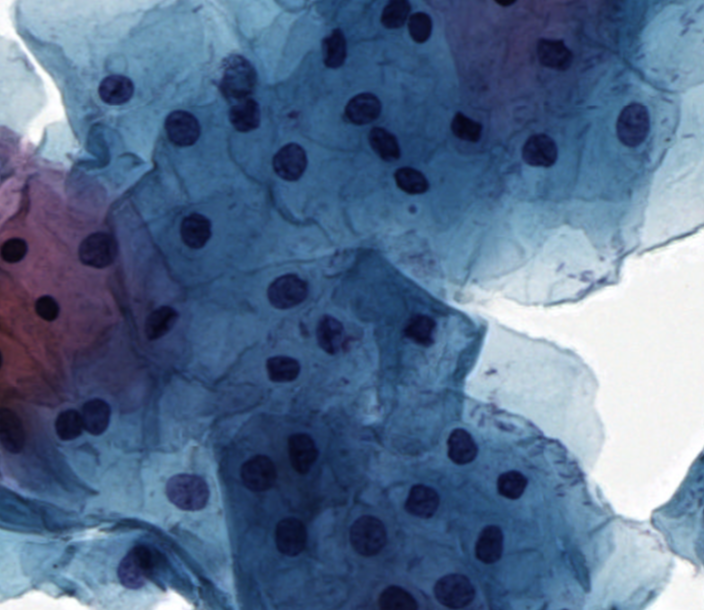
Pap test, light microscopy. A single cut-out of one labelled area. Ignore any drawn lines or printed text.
The finding here is intermediate squamous cell(s).